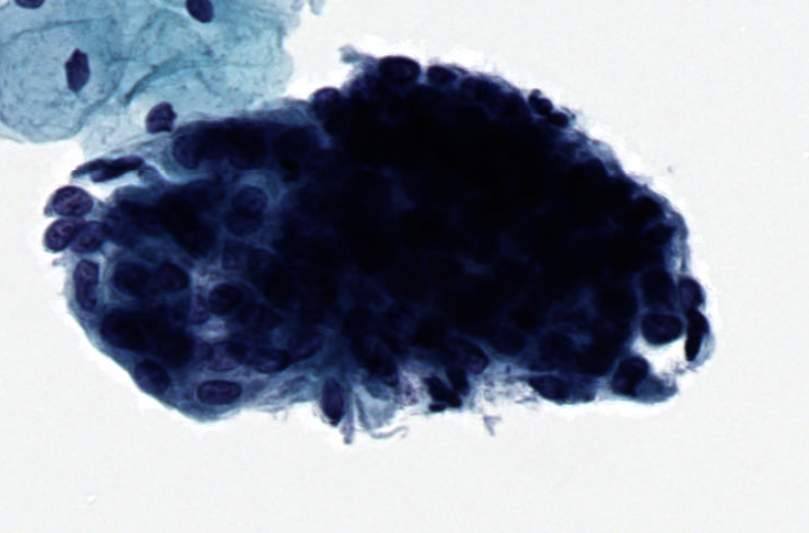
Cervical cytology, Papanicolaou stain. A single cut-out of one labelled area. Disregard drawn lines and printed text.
HSIL.